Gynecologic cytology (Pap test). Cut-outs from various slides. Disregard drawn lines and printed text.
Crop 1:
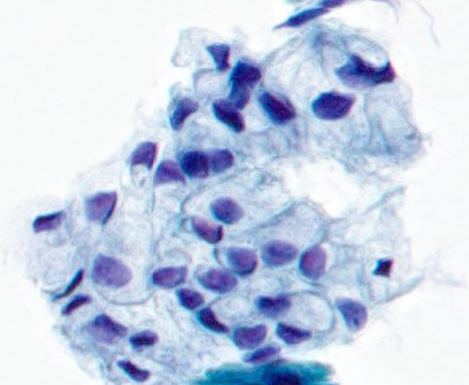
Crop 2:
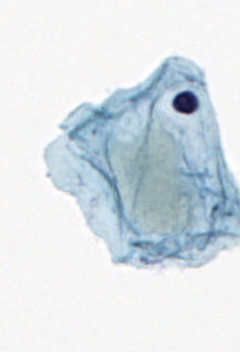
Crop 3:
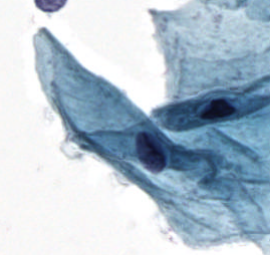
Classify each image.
Crop 1: endocervical cell(s)
Crop 2: superficial squamous cell(s)
Crop 3: intermediate squamous cell(s)